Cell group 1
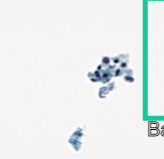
Papanicolaou-stained cervical cytology.
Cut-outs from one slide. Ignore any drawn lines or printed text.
Finding: polymorphonuclear neutrophil(s)
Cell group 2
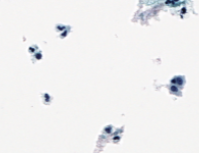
Finding: polymorphonuclear neutrophil(s)
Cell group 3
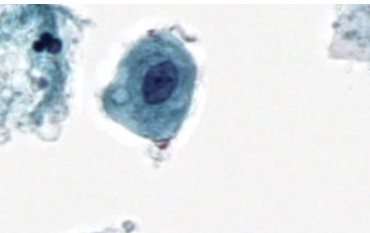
Finding: parabasal cell(s)
Category: normal cellular component
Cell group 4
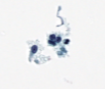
Finding: polymorphonuclear neutrophil(s)